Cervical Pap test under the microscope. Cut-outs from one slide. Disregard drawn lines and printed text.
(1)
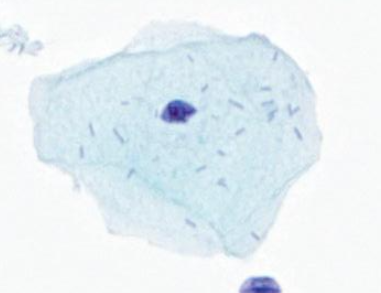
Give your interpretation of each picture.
This shows superficial squamous cell(s).
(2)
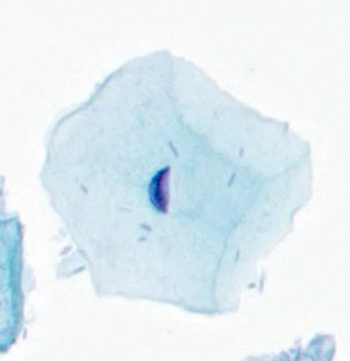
Interpretation: superficial squamous cell(s).
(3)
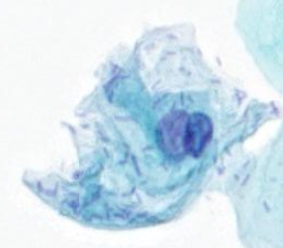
Intermediate squamous cell(s). Category: normal cellular component.
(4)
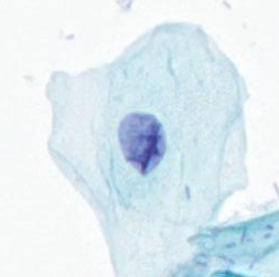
Seen here: intermediate squamous cell(s) (category: normal cellular component).
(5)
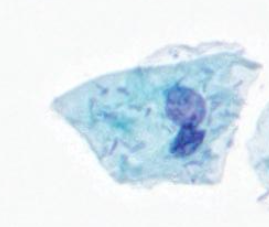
Read as intermediate squamous cell(s).
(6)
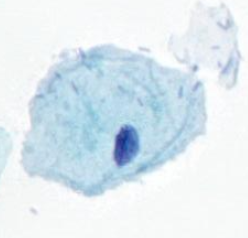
This shows intermediate squamous cell(s).